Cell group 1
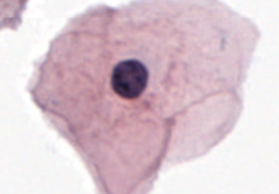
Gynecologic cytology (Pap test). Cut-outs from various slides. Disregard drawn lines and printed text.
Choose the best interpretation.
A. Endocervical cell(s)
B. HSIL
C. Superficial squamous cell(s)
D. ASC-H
C. Superficial squamous cell(s)
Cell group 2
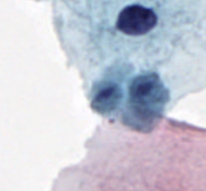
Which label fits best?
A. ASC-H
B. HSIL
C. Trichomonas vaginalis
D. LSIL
C. Trichomonas vaginalis
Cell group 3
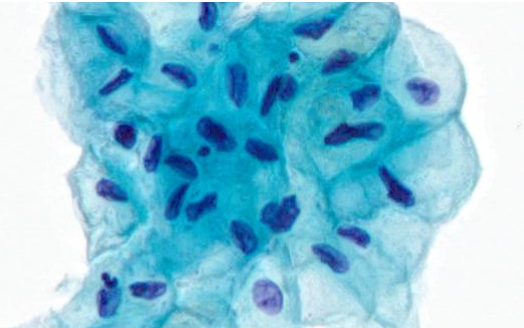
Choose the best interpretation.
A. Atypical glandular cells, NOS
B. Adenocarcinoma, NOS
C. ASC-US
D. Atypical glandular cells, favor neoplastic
C. ASC-US